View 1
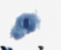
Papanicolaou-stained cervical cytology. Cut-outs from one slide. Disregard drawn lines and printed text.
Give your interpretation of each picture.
The finding here is squamous metaplasia.
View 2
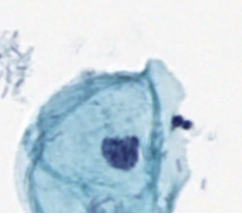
Interpretation: intermediate squamous cell(s).
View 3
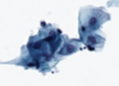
This shows squamous metaplasia.
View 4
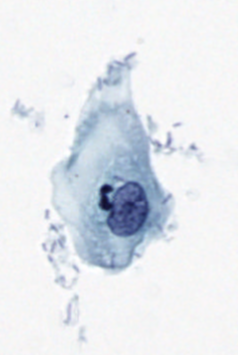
Squamous metaplasia. Category: non-neoplastic finding.
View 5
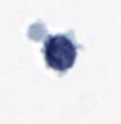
Read as lymphocyte(s).
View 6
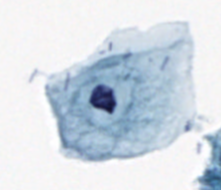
Seen here: intermediate squamous cell(s) (category: normal cellular component).